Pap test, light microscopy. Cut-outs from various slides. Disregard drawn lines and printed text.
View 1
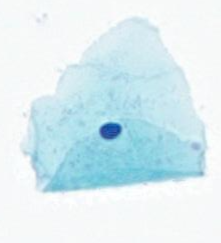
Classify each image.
This shows superficial squamous cell(s).
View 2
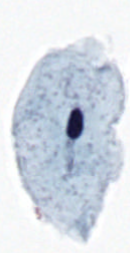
Intermediate squamous cell(s).
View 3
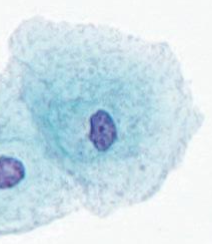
Intermediate squamous cell(s). Category: normal cellular component.
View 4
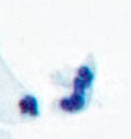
The finding here is neutrophil(s).
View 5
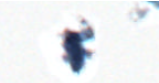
The finding here is histiocyte(s).